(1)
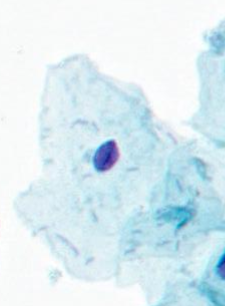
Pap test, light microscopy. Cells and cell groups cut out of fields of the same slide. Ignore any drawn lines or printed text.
Read as superficial squamous cell(s).
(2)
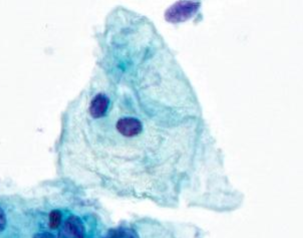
This shows atypical squamous cells of undetermined significance (ASC-US).
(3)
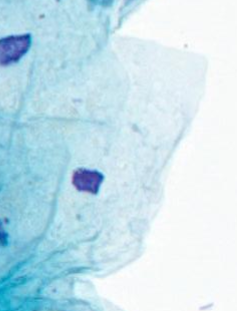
This shows atypical squamous cells of undetermined significance (ASC-US).
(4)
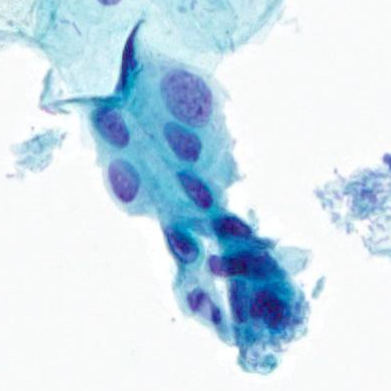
This shows high-grade squamous intraepithelial lesion (HSIL).
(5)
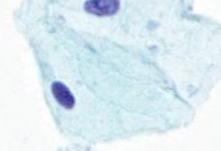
Superficial squamous cell(s). Category: normal cellular component.
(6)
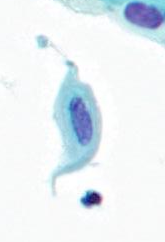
ASC-H.
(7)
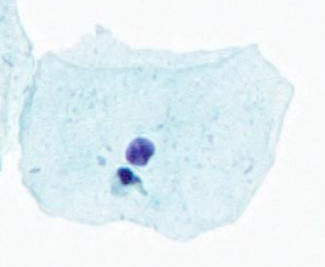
Seen here: atypical squamous cells of undetermined significance (ASC-US) (category: epithelial cell abnormality, squamous).
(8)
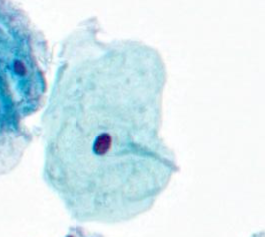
This shows superficial squamous cell(s).